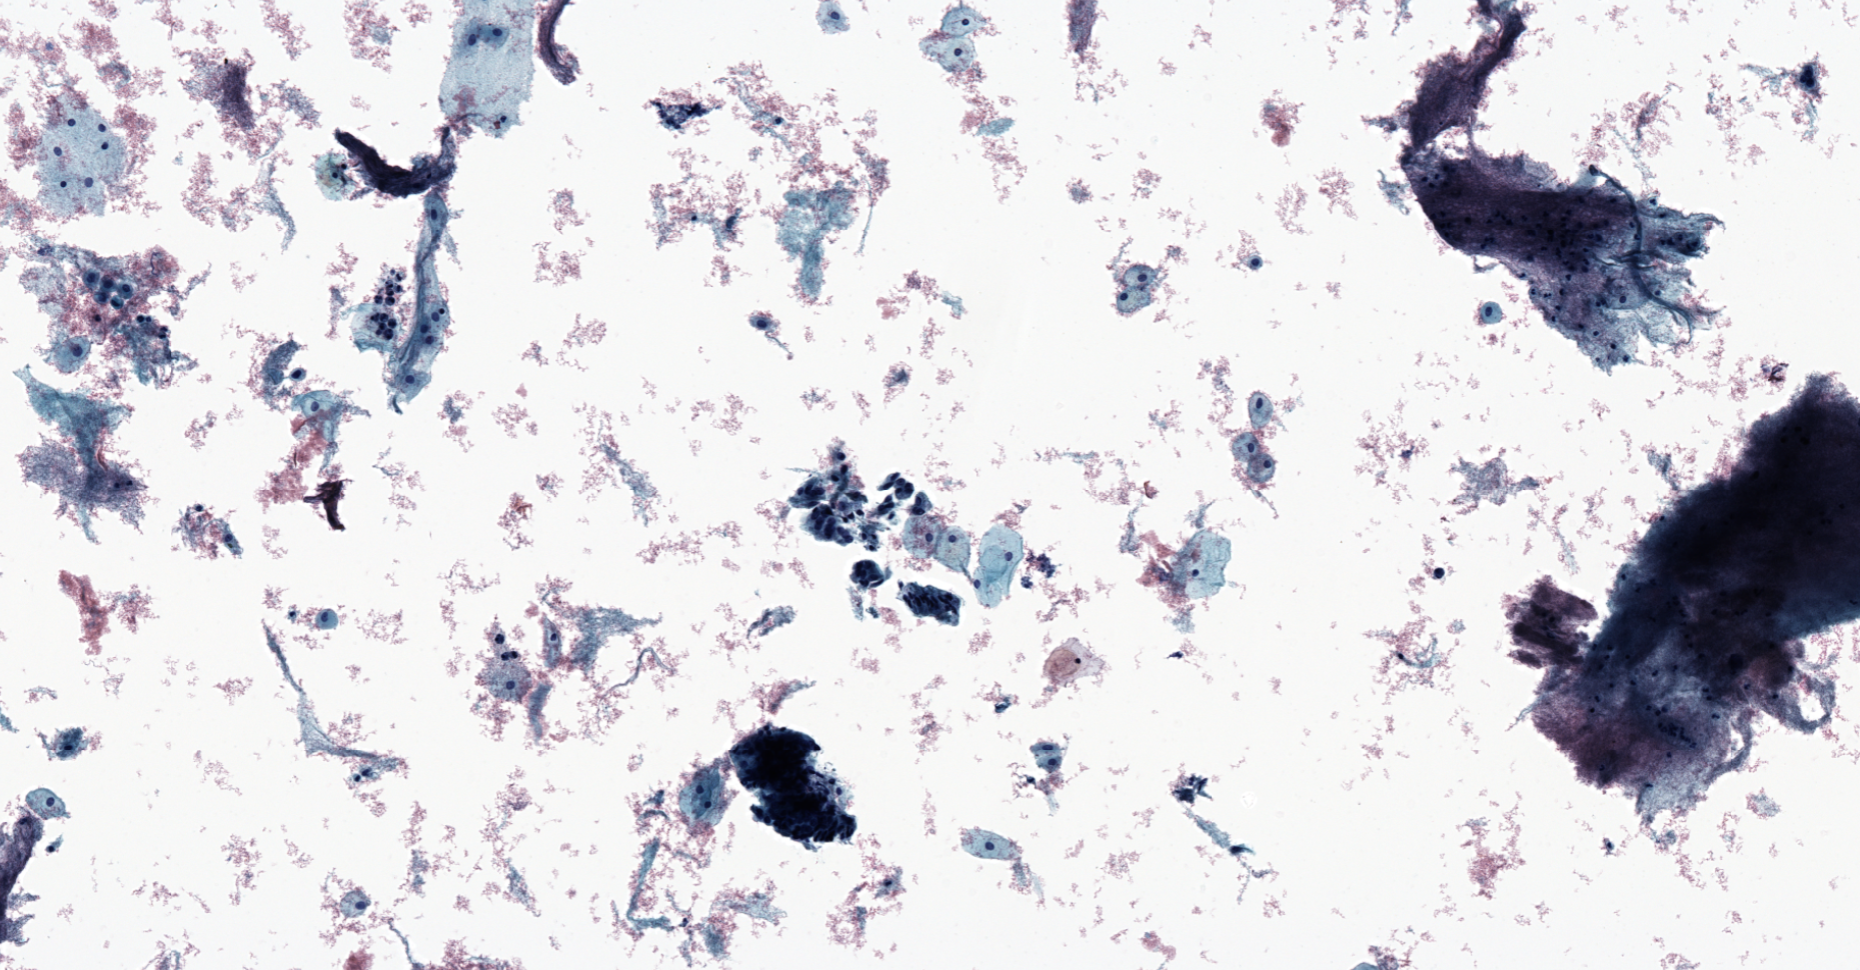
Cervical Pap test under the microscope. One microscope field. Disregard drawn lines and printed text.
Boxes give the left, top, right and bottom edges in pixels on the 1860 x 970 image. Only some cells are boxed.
1. Squamous metaplasia: left=33, top=711, right=98, bottom=780
2. Squamous metaplasia: left=54, top=246, right=190, bottom=395
3. Squamous metaplasia: left=269, top=354, right=322, bottom=400
4. Squamous metaplasia: left=303, top=597, right=361, bottom=642
5. Atypical endocervical cells, favor neoplastic: left=752, top=436, right=962, bottom=589
6. Squamous metaplasia: left=1017, top=731, right=1072, bottom=785
7. Squamous metaplasia: left=1455, top=281, right=1532, bottom=366